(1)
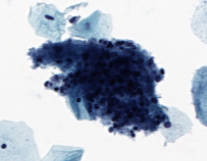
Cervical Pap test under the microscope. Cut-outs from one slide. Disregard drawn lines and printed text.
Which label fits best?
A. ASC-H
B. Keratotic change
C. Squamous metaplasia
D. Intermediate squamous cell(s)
A. ASC-H
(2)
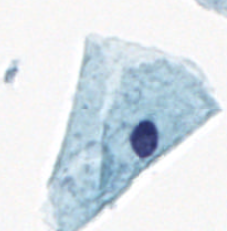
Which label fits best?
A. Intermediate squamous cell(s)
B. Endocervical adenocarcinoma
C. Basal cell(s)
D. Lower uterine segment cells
A. Intermediate squamous cell(s)
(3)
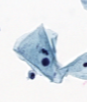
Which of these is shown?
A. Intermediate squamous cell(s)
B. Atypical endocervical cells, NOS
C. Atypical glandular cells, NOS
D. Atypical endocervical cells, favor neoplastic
A. Intermediate squamous cell(s)